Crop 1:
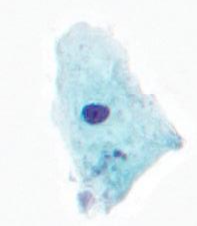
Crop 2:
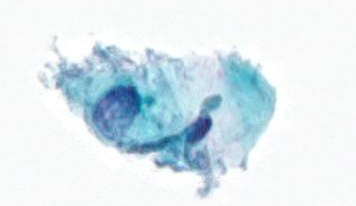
Cervical Pap test under the microscope.
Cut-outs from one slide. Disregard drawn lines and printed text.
Crop 1: intermediate squamous cell(s)
Crop 2: low-grade squamous intraepithelial lesion (LSIL)